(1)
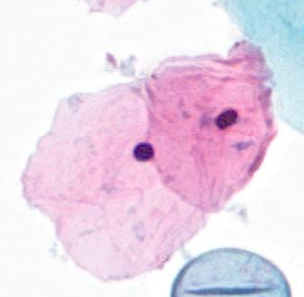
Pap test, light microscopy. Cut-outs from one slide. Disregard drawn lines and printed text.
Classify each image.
This shows superficial squamous cell(s).
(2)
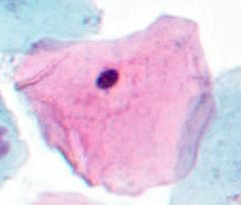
Interpretation: superficial squamous cell(s).
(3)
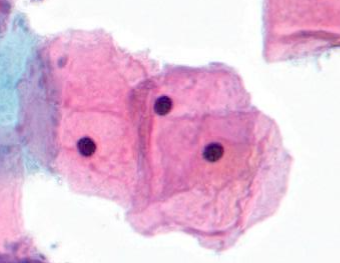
Superficial squamous cell(s). Category: normal cellular component.
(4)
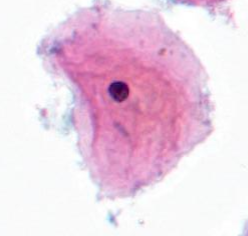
Read as superficial squamous cell(s).
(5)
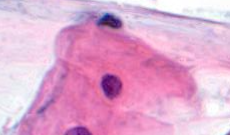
Seen here: ASC-US (category: epithelial cell abnormality, squamous).
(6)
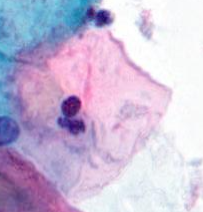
Read as superficial squamous cell(s).